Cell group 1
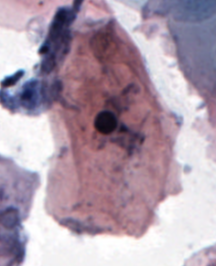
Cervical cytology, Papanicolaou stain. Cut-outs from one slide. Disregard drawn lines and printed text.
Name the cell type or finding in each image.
Superficial squamous cell(s). Category: normal cellular component.
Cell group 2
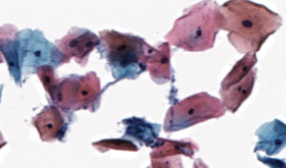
Read as Candida spp.
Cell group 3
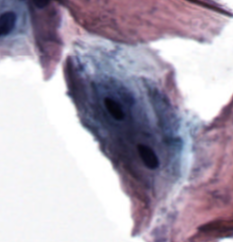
Superficial squamous cell(s).
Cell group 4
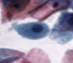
Read as squamous metaplasia.
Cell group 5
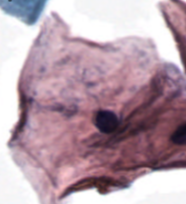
Read as superficial squamous cell(s).
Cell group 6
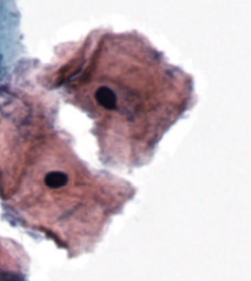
Interpretation: superficial squamous cell(s).
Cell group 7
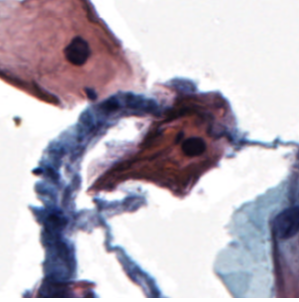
Candida spp.
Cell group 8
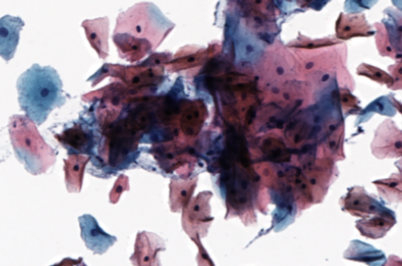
Seen here: Candida spp. (category: organism).